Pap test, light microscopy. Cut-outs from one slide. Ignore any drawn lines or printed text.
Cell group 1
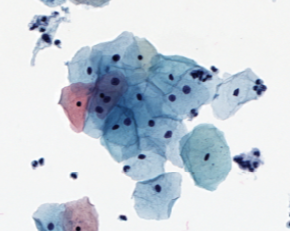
Finding: intermediate squamous cell(s)
Category: normal cellular component
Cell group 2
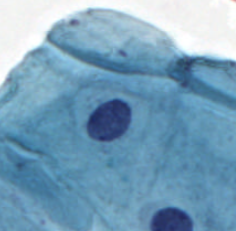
Finding: intermediate squamous cell(s)
Category: normal cellular component
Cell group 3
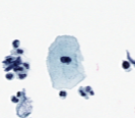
Finding: intermediate squamous cell(s)
Category: normal cellular component
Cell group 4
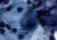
Finding: squamous cell(s) with repair
Category: non-neoplastic finding
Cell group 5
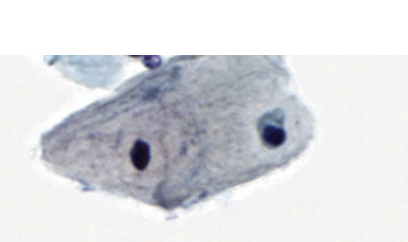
Finding: superficial squamous cell(s)
Category: normal cellular component
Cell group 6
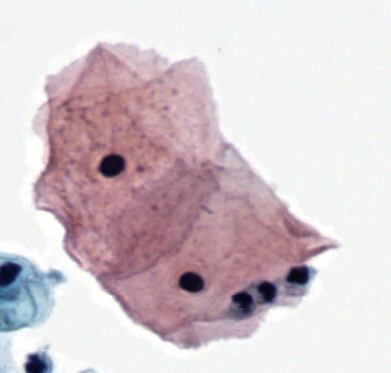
Finding: superficial squamous cell(s)
Category: normal cellular component
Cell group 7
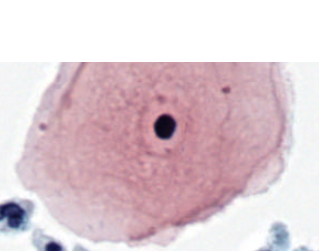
Finding: superficial squamous cell(s)
Category: normal cellular component
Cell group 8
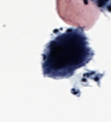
Finding: bacteria morphologically consistent with Actinomyces spp.
Category: organism